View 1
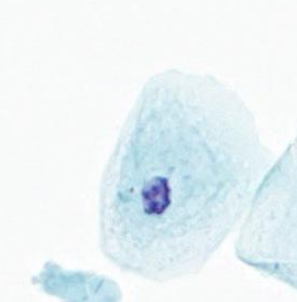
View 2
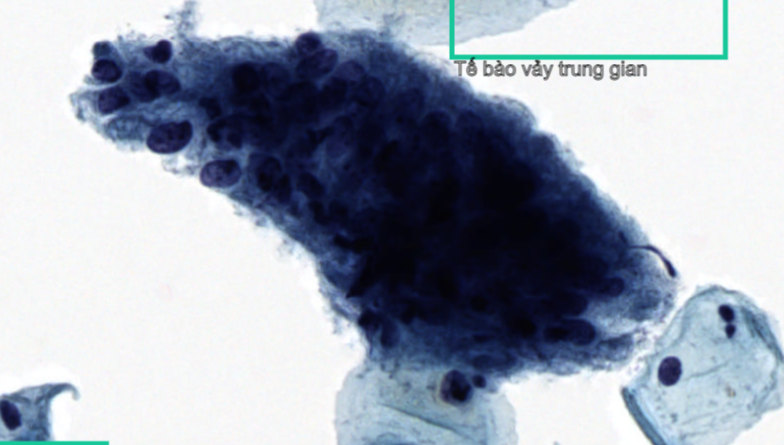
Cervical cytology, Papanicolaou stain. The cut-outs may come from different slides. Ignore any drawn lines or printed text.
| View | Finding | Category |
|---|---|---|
| 1 | superficial squamous cell(s) | normal cellular component |
| 2 | endocervical glandular cell(s) | normal cellular component |